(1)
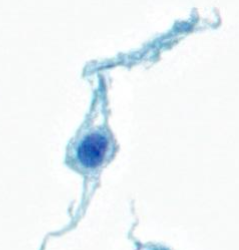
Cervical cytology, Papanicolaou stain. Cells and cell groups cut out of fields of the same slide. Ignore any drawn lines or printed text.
Seen here: parabasal cell(s) (category: normal cellular component).
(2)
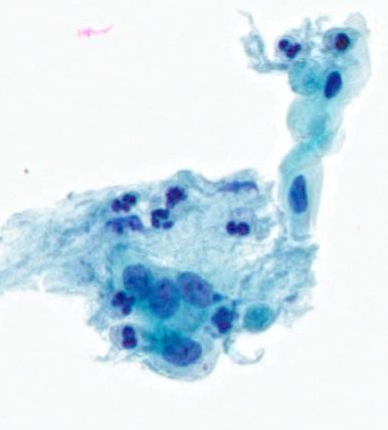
Seen here: squamous metaplasia (category: non-neoplastic finding).
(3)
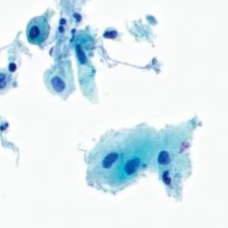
Interpretation: squamous metaplasia.
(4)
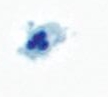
This shows polymorphonuclear neutrophil(s).
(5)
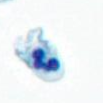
The finding here is polymorphonuclear neutrophil(s).
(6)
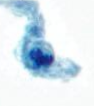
This shows polymorphonuclear neutrophil(s).
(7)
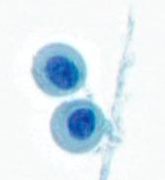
Seen here: parabasal cell(s) (category: normal cellular component).
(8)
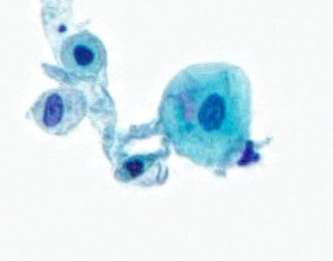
Squamous metaplasia. Category: non-neoplastic finding.